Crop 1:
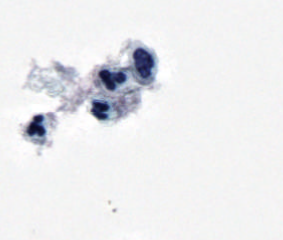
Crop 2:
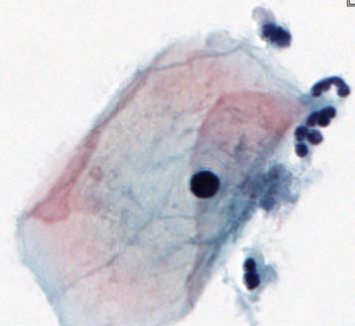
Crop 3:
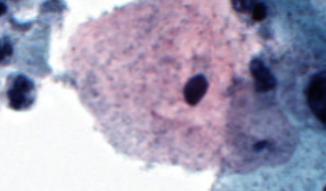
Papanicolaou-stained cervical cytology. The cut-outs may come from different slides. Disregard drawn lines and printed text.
Crop 1: polymorphonuclear neutrophil(s)
Crop 2: superficial squamous cell(s)
Crop 3: Gardnerella vaginalis